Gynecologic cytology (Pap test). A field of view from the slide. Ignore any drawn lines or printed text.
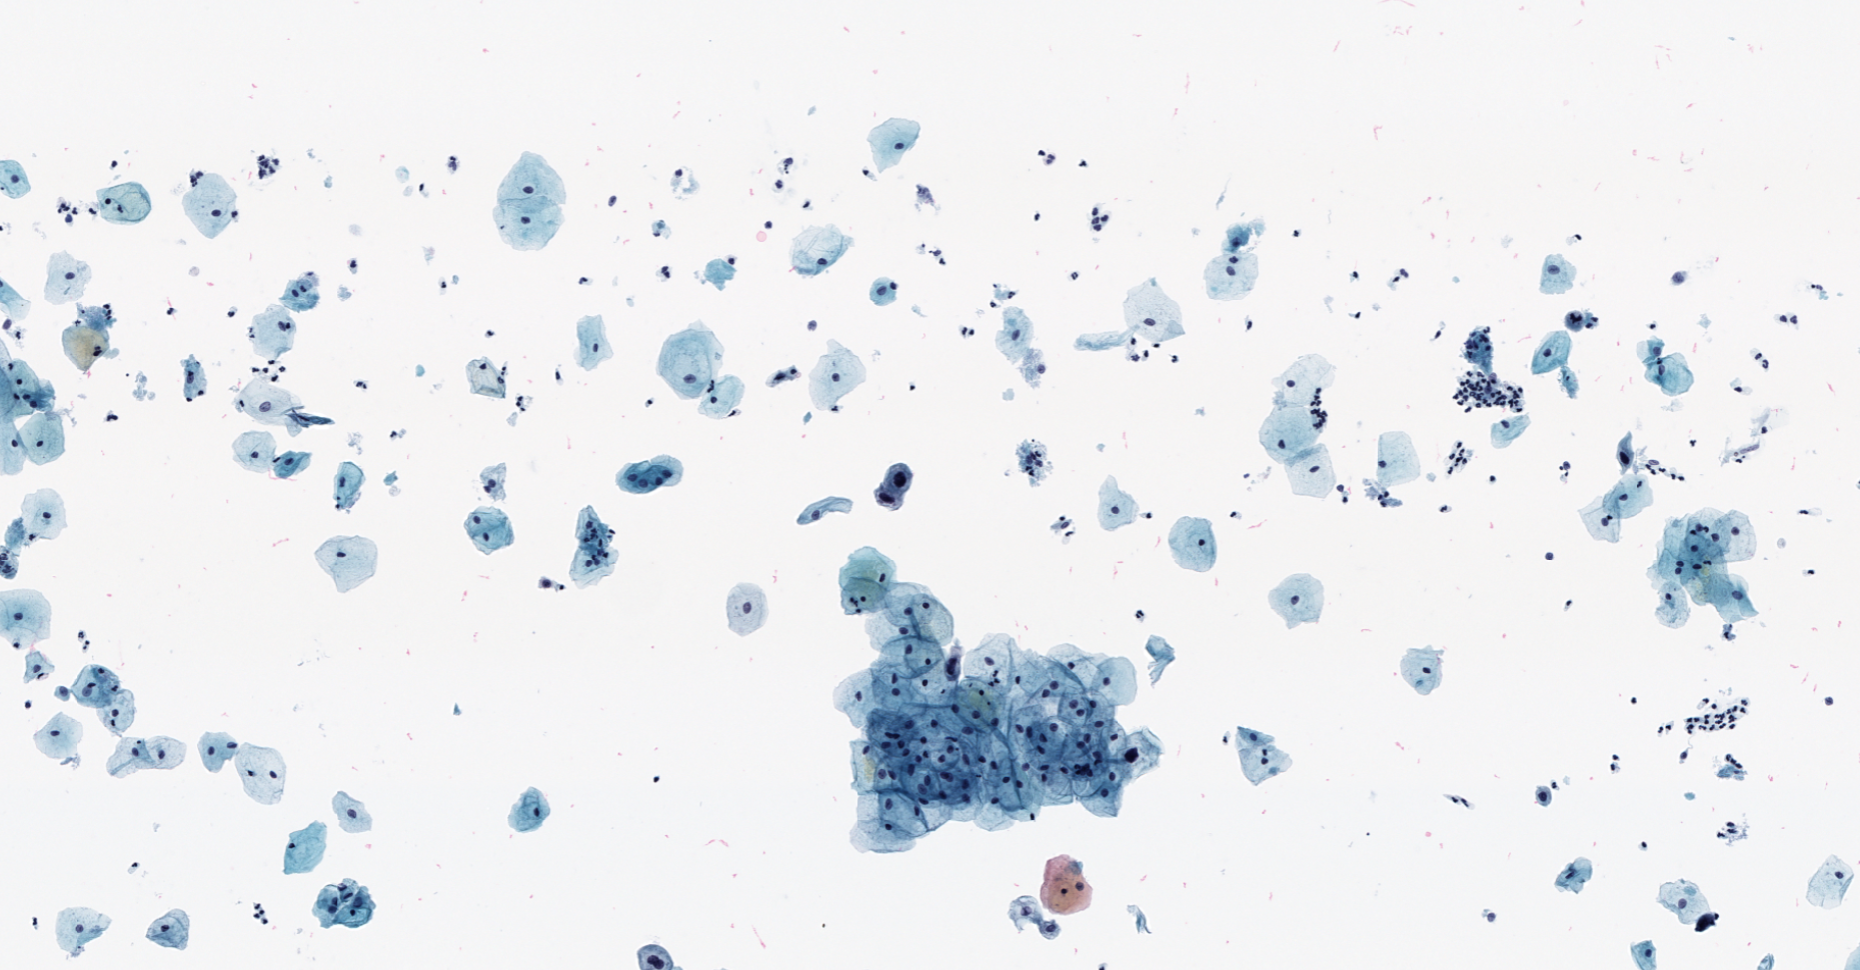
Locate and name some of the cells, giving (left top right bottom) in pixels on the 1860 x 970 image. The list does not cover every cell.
Atypical squamous cells, cannot exclude HSIL (ASC-H) at (830 434 951 574)
Squamous metaplasia at (859 269 905 314)
Atypical squamous cells, cannot exclude HSIL (ASC-H) at (1593 421 1652 481)